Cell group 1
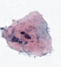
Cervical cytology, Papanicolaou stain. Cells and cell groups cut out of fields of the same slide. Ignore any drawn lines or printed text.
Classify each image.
Interpretation: superficial squamous cell(s).
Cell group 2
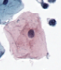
Superficial squamous cell(s). Category: normal cellular component.
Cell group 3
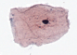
Read as superficial squamous cell(s).
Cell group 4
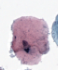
This shows superficial squamous cell(s).
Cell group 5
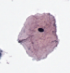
This shows superficial squamous cell(s).
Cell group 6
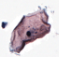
Read as superficial squamous cell(s).
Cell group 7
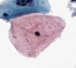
Read as superficial squamous cell(s).
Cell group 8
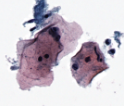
Seen here: superficial squamous cell(s) (category: normal cellular component).